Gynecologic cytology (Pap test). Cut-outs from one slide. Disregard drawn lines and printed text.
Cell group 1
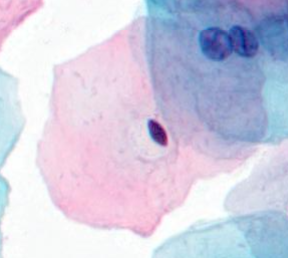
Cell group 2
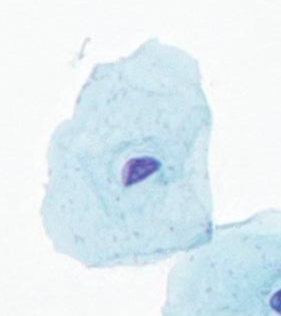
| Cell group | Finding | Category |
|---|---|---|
| 1 | superficial squamous cell(s) | normal cellular component |
| 2 | intermediate squamous cell(s) | normal cellular component |